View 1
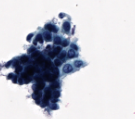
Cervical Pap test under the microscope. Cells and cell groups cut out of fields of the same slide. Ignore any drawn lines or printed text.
Finding: HSIL
Category: epithelial cell abnormality, squamous
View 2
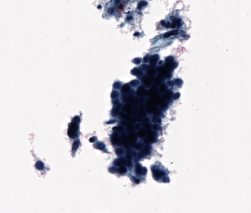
Finding: atypical squamous cells, cannot exclude HSIL (ASC-H)
Category: epithelial cell abnormality, squamous
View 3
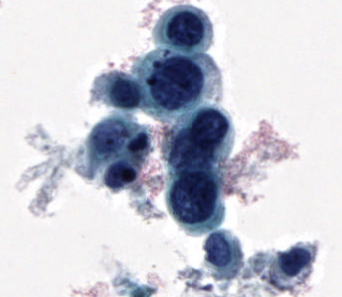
Finding: squamous cell carcinoma (SCC)
Category: epithelial cell abnormality, squamous
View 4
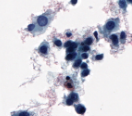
Finding: squamous cell carcinoma (SCC)
Category: epithelial cell abnormality, squamous
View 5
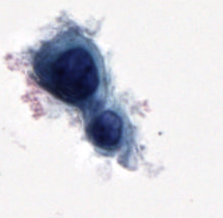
Finding: HSIL
Category: epithelial cell abnormality, squamous
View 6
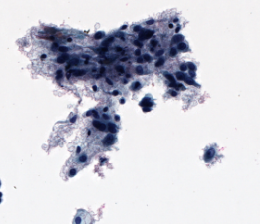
Finding: atypical squamous cells, cannot exclude HSIL (ASC-H)
Category: epithelial cell abnormality, squamous